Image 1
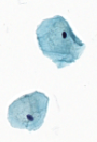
Papanicolaou-stained cervical cytology.
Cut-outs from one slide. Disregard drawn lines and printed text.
Interpretation: superficial squamous cell(s).
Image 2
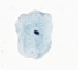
Superficial squamous cell(s). Category: normal cellular component.
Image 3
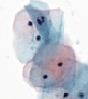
The finding here is superficial squamous cell(s).
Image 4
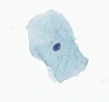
Seen here: intermediate squamous cell(s) (category: normal cellular component).